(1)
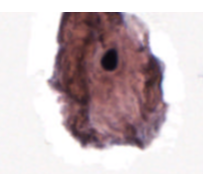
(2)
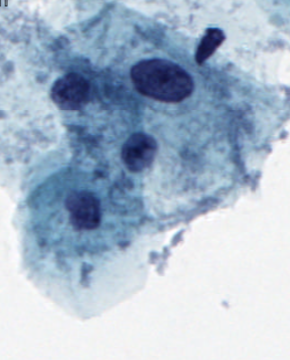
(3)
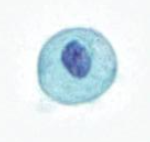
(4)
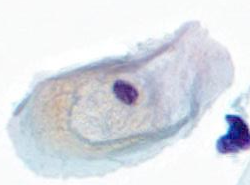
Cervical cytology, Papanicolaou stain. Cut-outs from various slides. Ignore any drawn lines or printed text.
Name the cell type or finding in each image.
Image 1: superficial squamous cell(s)
Image 2: intermediate squamous cell(s)
Image 3: squamous metaplasia
Image 4: intermediate squamous cell(s)